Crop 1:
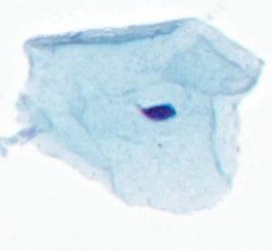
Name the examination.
Cervical Pap test under the microscope.
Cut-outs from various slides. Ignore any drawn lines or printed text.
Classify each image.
Superficial squamous cell(s).
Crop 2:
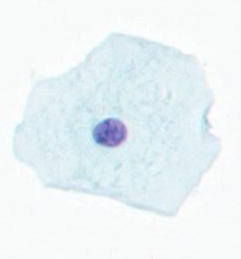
Intermediate squamous cell(s).
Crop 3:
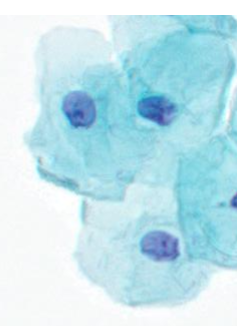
Intermediate squamous cell(s).
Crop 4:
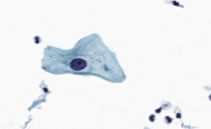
ASC-US. Category: epithelial cell abnormality, squamous.